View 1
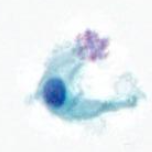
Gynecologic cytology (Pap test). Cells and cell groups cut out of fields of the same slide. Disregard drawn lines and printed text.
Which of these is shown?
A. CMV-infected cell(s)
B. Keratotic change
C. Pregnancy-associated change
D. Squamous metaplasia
D. Squamous metaplasia
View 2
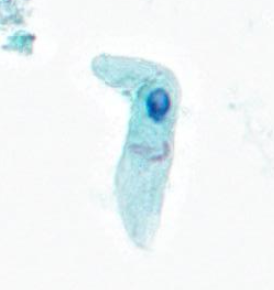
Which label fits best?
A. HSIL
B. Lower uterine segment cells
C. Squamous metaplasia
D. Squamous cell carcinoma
C. Squamous metaplasia
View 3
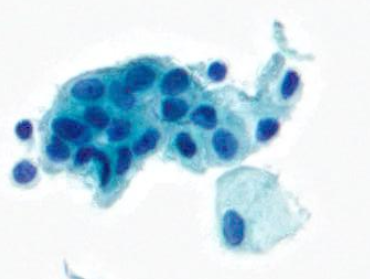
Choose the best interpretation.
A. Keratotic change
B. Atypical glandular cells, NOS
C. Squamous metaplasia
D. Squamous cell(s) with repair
C. Squamous metaplasia